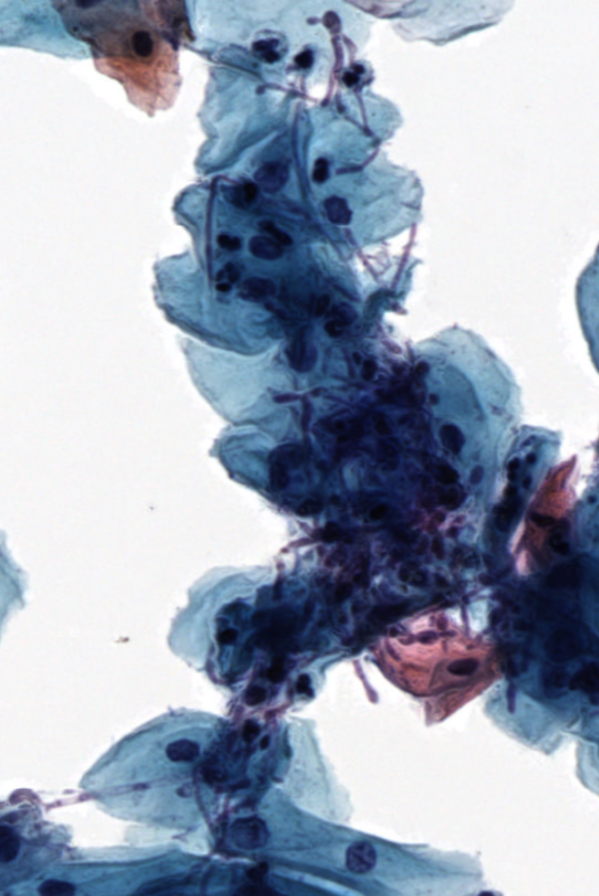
Cervical cytology, Papanicolaou stain.
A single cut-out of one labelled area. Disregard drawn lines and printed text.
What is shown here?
Interpretation: Candida spp.